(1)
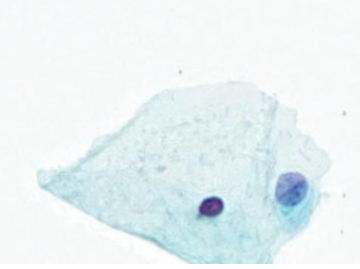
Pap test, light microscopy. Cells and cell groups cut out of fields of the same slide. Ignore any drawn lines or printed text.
Seen here: superficial squamous cell(s) (category: normal cellular component).
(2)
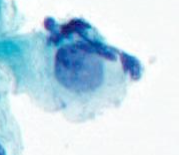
LSIL.
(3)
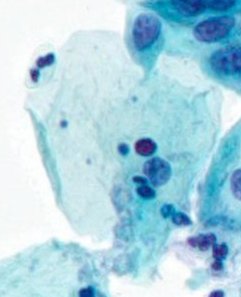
LSIL. Category: epithelial cell abnormality, squamous.
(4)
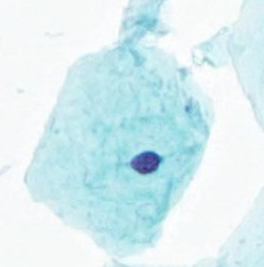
The finding here is superficial squamous cell(s).
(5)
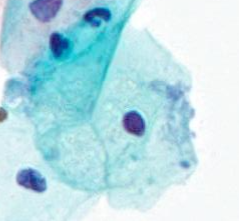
Interpretation: ASC-US.
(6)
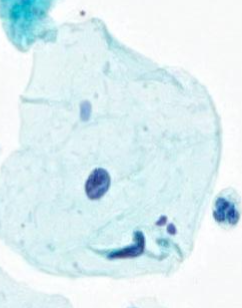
Superficial squamous cell(s). Category: normal cellular component.